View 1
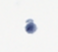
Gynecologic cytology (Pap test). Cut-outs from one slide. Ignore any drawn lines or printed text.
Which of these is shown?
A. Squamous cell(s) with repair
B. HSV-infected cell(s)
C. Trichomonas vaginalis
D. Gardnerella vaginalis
C. Trichomonas vaginalis
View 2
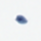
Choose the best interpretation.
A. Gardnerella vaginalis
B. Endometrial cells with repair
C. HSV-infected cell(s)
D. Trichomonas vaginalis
D. Trichomonas vaginalis